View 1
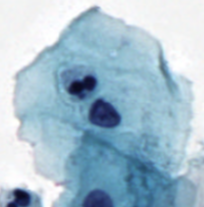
Cervical Pap test under the microscope.
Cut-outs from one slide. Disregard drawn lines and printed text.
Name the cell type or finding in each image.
Intermediate squamous cell(s).
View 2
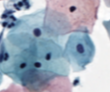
Intermediate squamous cell(s). Category: normal cellular component.
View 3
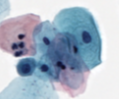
Read as intermediate squamous cell(s).
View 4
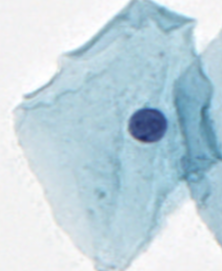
Seen here: intermediate squamous cell(s) (category: normal cellular component).